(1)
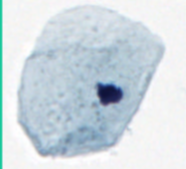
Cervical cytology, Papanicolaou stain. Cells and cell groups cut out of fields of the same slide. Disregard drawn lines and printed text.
Intermediate squamous cell(s).
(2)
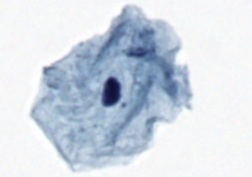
Intermediate squamous cell(s). Category: normal cellular component.